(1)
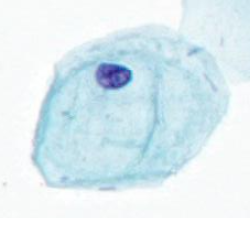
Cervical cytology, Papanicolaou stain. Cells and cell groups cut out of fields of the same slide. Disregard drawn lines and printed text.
Superficial squamous cell(s). Category: normal cellular component.
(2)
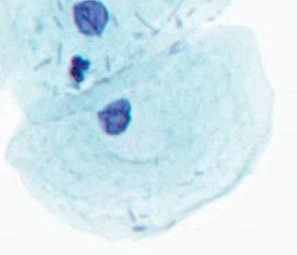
Superficial squamous cell(s).
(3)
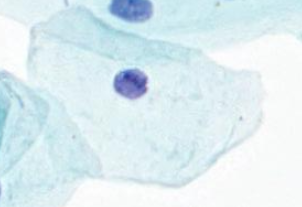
Superficial squamous cell(s).
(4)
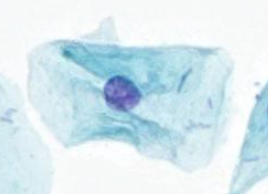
Read as intermediate squamous cell(s).
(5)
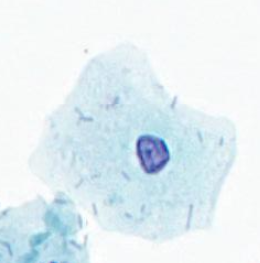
This shows superficial squamous cell(s).
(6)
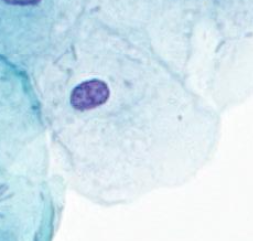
Interpretation: superficial squamous cell(s).